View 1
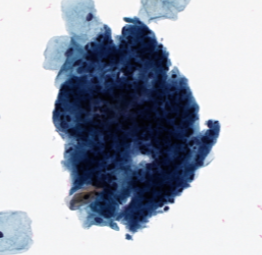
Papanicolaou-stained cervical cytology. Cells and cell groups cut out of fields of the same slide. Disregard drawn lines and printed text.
Read as atypical squamous cells, cannot exclude HSIL (ASC-H).
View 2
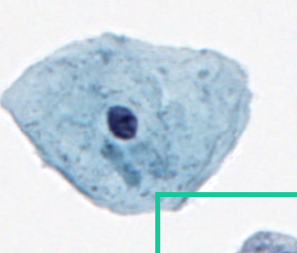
Interpretation: intermediate squamous cell(s).
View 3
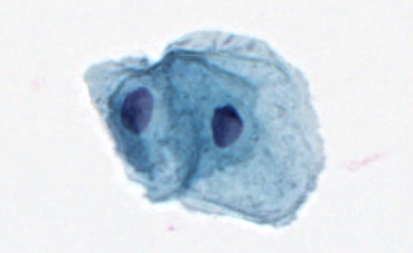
This shows intermediate squamous cell(s).
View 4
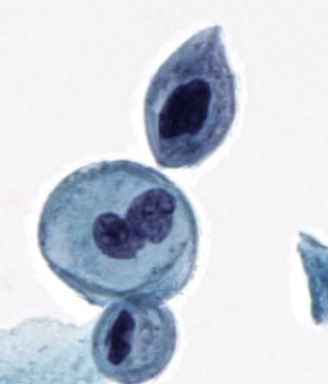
High-grade squamous intraepithelial lesion (HSIL).